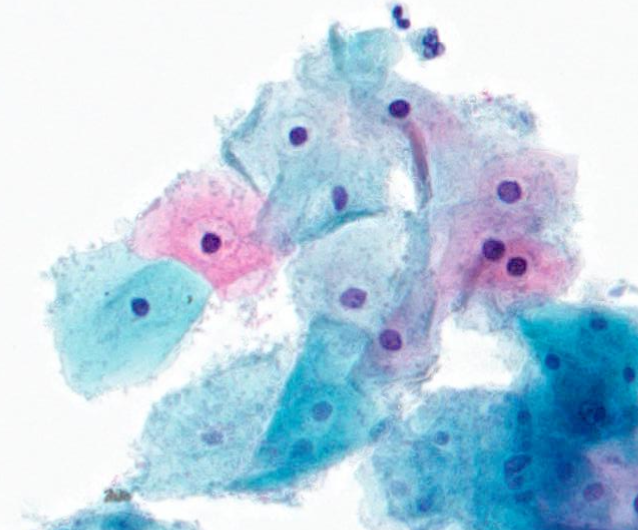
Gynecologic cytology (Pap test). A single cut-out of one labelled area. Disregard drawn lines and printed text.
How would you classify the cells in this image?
Interpretation: superficial squamous cell(s).